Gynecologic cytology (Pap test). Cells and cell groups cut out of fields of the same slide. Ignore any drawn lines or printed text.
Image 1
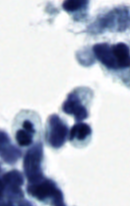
{"finding": "neutrophil(s)"}
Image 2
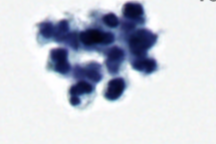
{"finding": "neutrophil(s)"}
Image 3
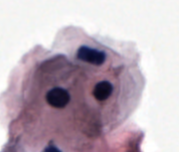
{"finding": "superficial squamous cell(s)", "category": "normal cellular component"}